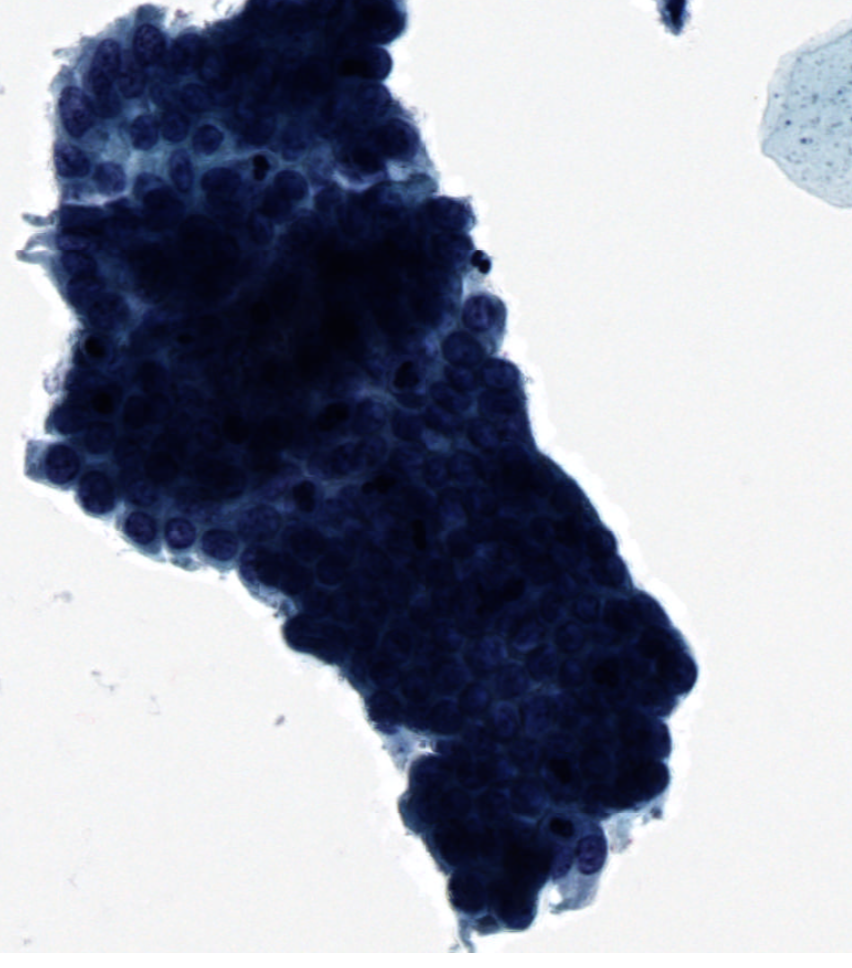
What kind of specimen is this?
Papanicolaou-stained cervical cytology.
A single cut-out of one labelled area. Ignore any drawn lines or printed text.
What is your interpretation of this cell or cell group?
Read as endocervical glandular cell(s).